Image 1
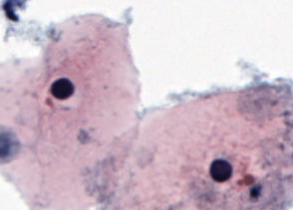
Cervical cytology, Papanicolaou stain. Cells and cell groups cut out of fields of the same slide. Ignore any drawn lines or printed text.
Interpretation: superficial squamous cell(s).
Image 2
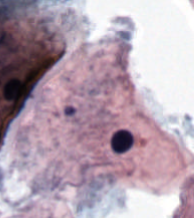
Read as superficial squamous cell(s).
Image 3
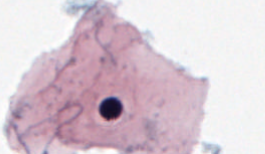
Superficial squamous cell(s).